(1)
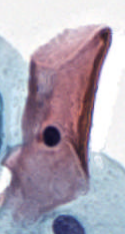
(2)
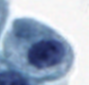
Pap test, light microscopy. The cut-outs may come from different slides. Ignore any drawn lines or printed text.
Image 1: superficial squamous cell(s)
Image 2: parabasal cell(s)